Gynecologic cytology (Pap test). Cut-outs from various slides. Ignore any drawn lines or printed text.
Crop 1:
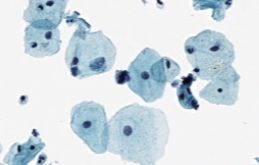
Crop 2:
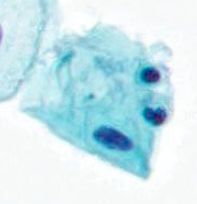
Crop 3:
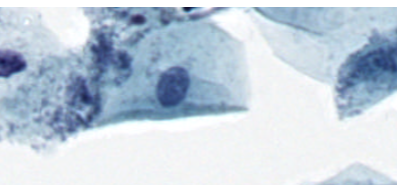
Crop 1: intermediate squamous cell(s)
Crop 2: superficial squamous cell(s)
Crop 3: intermediate squamous cell(s)